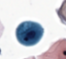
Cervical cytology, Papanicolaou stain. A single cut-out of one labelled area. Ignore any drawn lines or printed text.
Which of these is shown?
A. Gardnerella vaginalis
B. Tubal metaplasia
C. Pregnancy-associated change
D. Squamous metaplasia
D. Squamous metaplasia